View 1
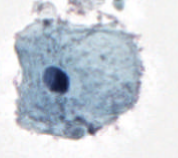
Cervical cytology, Papanicolaou stain.
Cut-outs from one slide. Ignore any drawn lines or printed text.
This shows intermediate squamous cell(s).
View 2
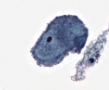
The finding here is shift in flora suggestive of bacterial vaginosis.